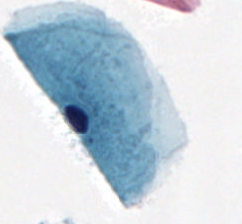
Papanicolaou-stained cervical cytology.
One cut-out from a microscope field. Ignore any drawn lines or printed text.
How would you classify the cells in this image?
Seen here: superficial squamous cell(s) (category: normal cellular component).